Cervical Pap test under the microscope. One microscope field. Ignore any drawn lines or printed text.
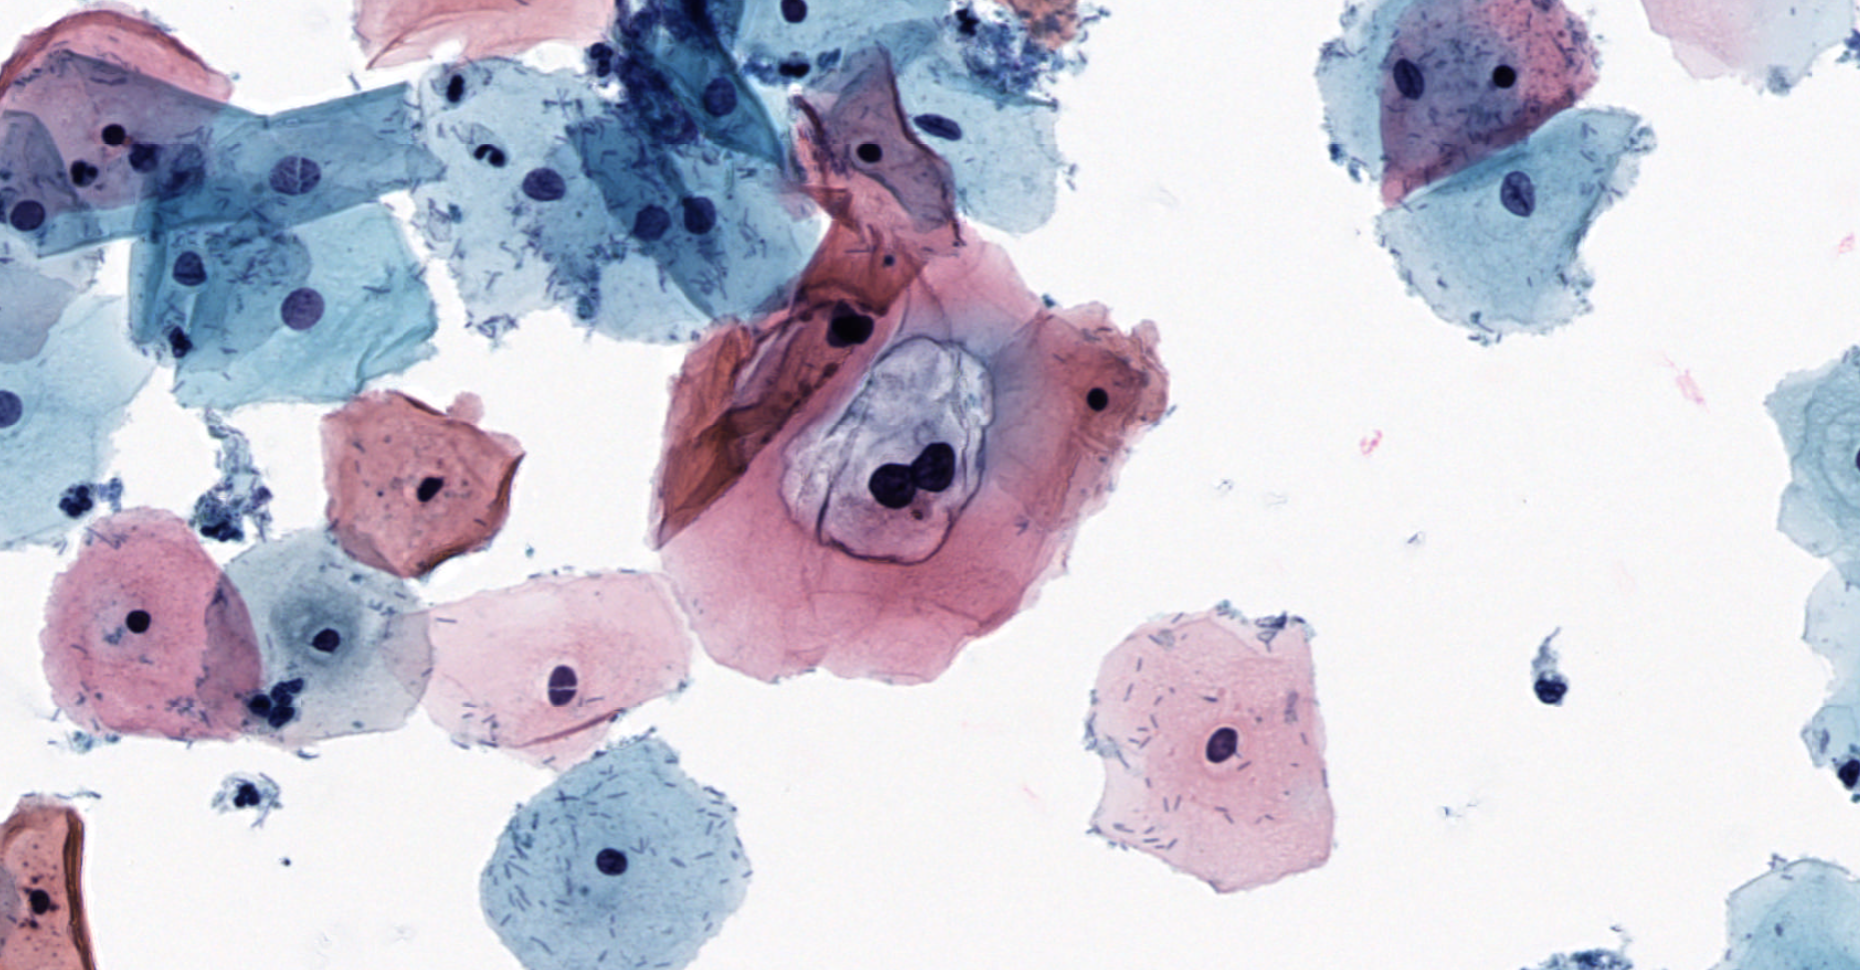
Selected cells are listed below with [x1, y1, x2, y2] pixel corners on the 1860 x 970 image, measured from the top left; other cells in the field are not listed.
1. Low-grade squamous intraepithelial lesion (LSIL): [579, 184, 1198, 735]